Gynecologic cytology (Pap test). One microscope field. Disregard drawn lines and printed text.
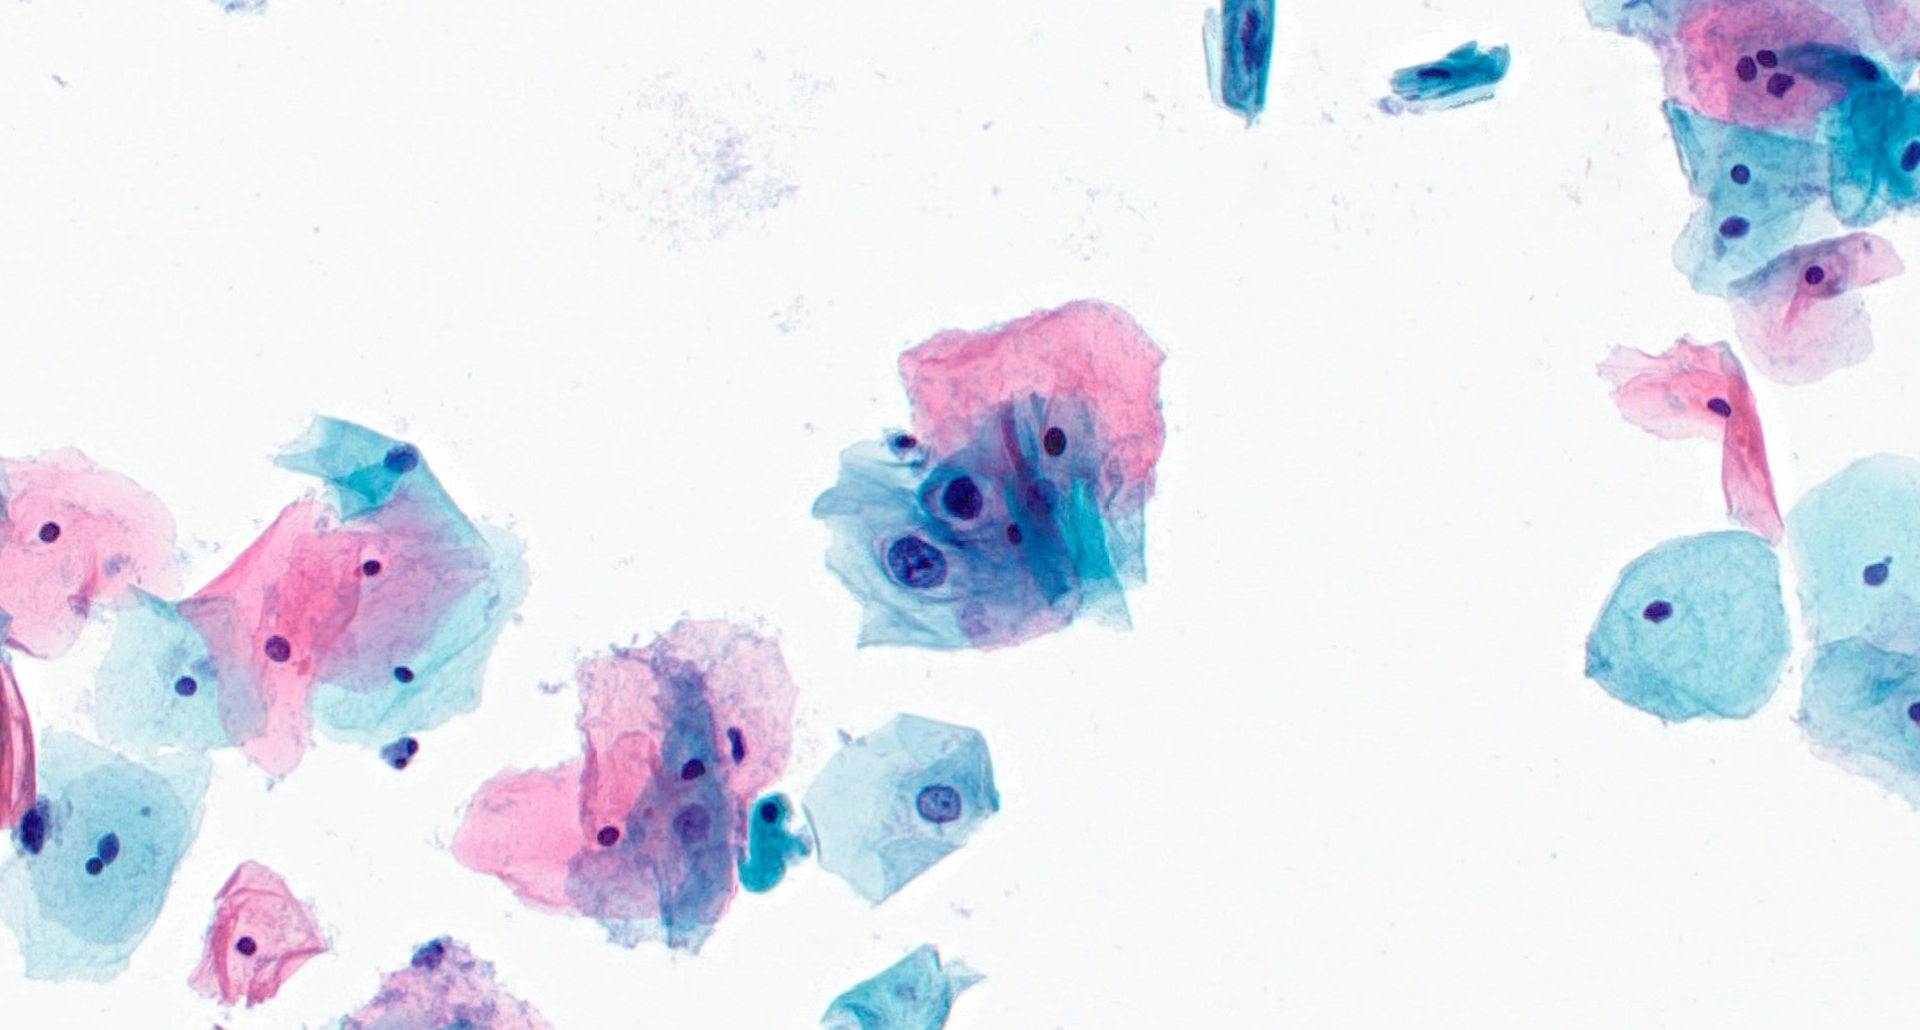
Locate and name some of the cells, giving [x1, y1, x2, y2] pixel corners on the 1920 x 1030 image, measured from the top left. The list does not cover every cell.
- [151, 478, 381, 789]: superficial squamous cell(s)
- [760, 288, 1198, 656]: LSIL
- [787, 692, 1058, 947]: intermediate squamous cell(s)
- [1532, 460, 1800, 735]: intermediate squamous cell(s)